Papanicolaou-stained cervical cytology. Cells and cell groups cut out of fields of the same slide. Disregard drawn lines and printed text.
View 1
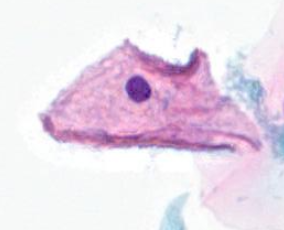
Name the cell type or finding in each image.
Read as superficial squamous cell(s).
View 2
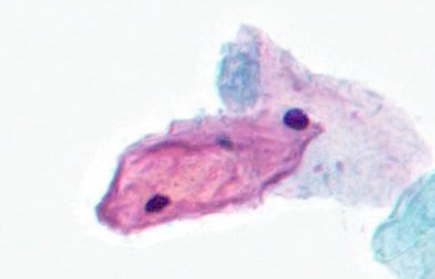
Superficial squamous cell(s). Category: normal cellular component.
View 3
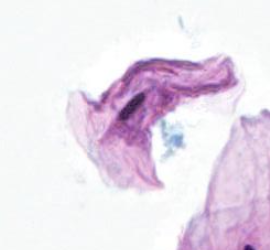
Seen here: superficial squamous cell(s) (category: normal cellular component).
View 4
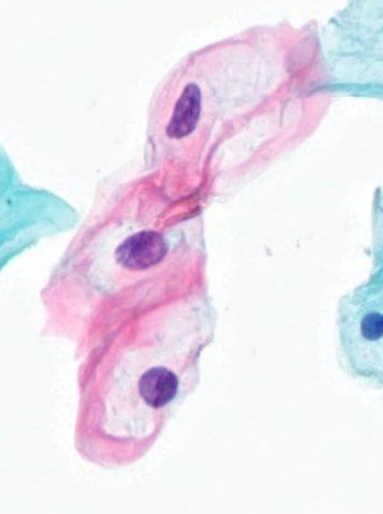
This shows low-grade squamous intraepithelial lesion (LSIL).
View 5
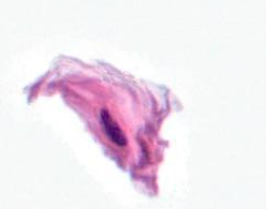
The finding here is superficial squamous cell(s).